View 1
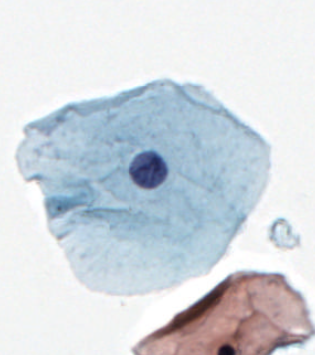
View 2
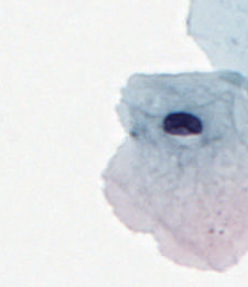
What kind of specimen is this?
Papanicolaou-stained cervical cytology.
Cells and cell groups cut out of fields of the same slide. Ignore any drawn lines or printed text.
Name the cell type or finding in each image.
View 1: intermediate squamous cell(s)
View 2: intermediate squamous cell(s)